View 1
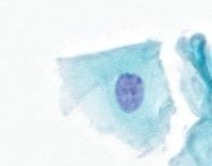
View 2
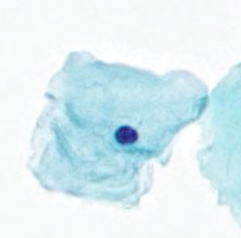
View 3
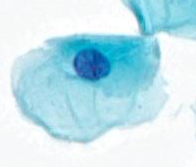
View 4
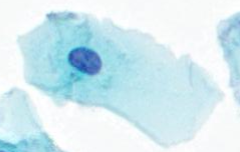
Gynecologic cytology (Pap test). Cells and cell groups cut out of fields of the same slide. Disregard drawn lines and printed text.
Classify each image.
View 1: intermediate squamous cell(s)
View 2: superficial squamous cell(s)
View 3: intermediate squamous cell(s)
View 4: intermediate squamous cell(s)